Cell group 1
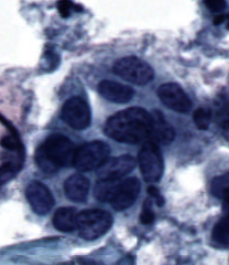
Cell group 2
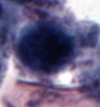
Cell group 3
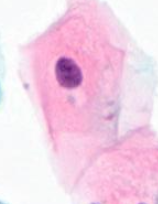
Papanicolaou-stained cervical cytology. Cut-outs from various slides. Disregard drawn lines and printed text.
Cell group 1: HSIL
Cell group 2: ASC-H
Cell group 3: superficial squamous cell(s)